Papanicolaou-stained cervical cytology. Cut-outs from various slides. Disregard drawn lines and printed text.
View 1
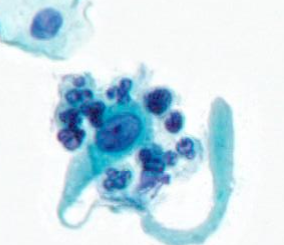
Seen here: squamous metaplasia (category: non-neoplastic finding).
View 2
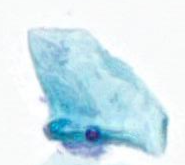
Seen here: intermediate squamous cell(s) (category: normal cellular component).
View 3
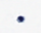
This shows neutrophil(s).
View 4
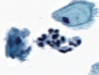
Neutrophil(s).